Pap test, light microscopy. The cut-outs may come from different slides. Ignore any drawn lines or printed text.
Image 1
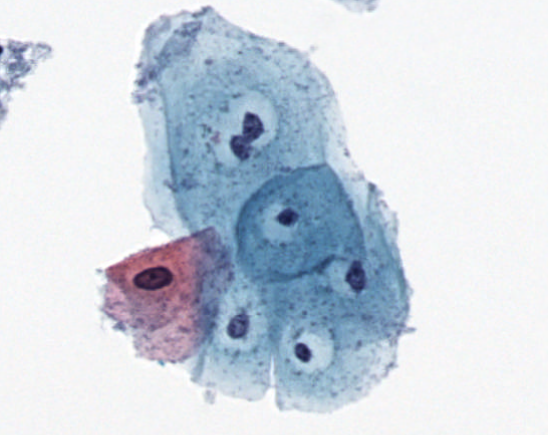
Read as superficial squamous cell(s).
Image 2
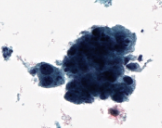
Seen here: HSIL (category: epithelial cell abnormality, squamous).
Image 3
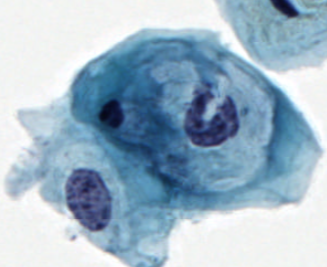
Low-grade squamous intraepithelial lesion (LSIL). Category: epithelial cell abnormality, squamous.
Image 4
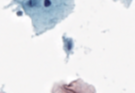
Seen here: Trichomonas vaginalis (category: organism).
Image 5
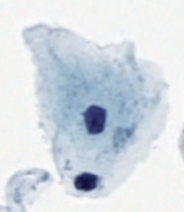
Read as intermediate squamous cell(s).
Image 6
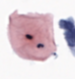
Read as superficial squamous cell(s).
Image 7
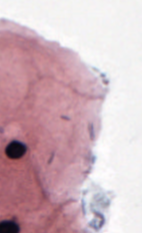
This shows superficial squamous cell(s).
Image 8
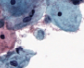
Trichomonas vaginalis. Category: organism.